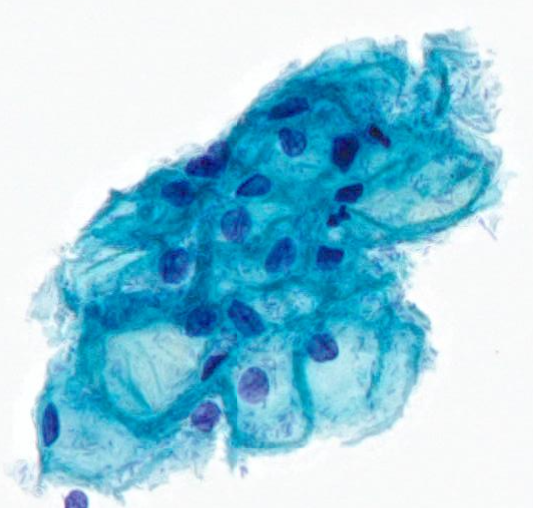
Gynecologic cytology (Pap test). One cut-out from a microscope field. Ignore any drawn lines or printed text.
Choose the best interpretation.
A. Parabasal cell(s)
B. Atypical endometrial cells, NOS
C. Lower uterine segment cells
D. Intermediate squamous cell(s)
D. Intermediate squamous cell(s)